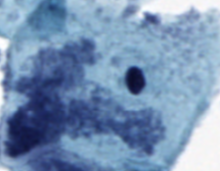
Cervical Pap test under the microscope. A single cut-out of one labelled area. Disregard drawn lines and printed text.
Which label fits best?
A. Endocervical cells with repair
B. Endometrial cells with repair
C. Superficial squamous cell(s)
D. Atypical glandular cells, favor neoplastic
C. Superficial squamous cell(s)